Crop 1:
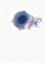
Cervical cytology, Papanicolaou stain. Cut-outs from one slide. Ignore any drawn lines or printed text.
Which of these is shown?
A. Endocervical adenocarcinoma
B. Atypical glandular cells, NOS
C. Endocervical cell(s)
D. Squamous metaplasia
D. Squamous metaplasia
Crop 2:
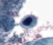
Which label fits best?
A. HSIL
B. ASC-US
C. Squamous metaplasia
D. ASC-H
C. Squamous metaplasia